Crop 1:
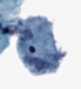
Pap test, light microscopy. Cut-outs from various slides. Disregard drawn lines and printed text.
This shows Gardnerella vaginalis (shift in flora suggestive of bacterial vaginosis).
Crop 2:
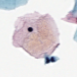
Superficial squamous cell(s). Category: normal cellular component.
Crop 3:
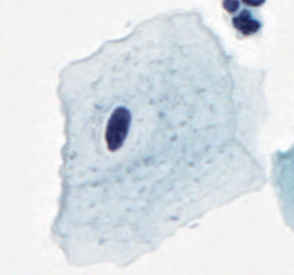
Interpretation: superficial squamous cell(s).
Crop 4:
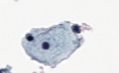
Interpretation: superficial squamous cell(s).
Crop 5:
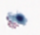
The finding here is squamous metaplasia.